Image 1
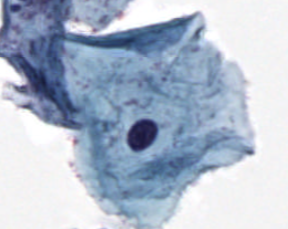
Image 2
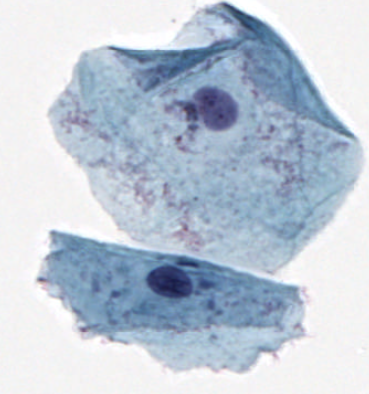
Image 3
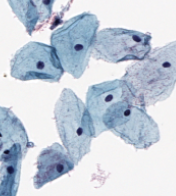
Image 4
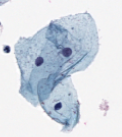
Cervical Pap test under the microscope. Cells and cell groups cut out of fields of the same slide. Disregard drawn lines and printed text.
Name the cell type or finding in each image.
Image 1: intermediate squamous cell(s)
Image 2: intermediate squamous cell(s)
Image 3: intermediate squamous cell(s)
Image 4: intermediate squamous cell(s)